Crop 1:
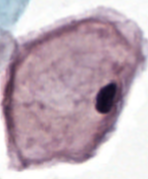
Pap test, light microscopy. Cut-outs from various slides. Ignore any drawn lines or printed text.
{"finding": "superficial squamous cell(s)", "category": "normal cellular component"}
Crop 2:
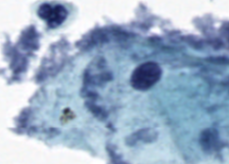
{"finding": "Gardnerella vaginalis", "category": "organism"}
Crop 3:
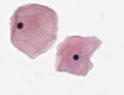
{"finding": "superficial squamous cell(s)", "category": "normal cellular component"}
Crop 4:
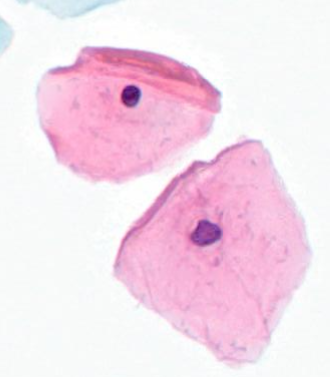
{"finding": "superficial squamous cell(s)", "category": "normal cellular component"}
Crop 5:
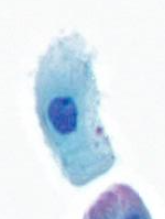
{"finding": "squamous metaplasia", "category": "non-neoplastic finding"}